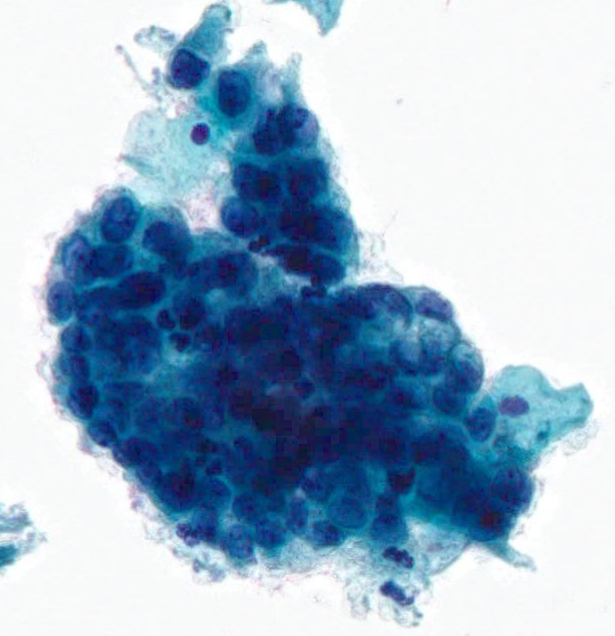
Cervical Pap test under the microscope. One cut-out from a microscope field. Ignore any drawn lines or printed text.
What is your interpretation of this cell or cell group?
Interpretation: endocervical glandular cell(s).